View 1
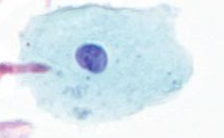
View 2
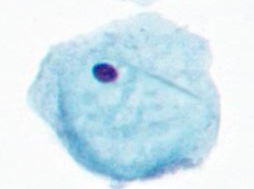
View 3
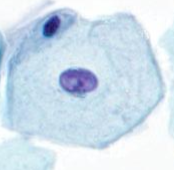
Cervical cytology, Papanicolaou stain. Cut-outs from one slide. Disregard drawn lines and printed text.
View 1: intermediate squamous cell(s)
View 2: superficial squamous cell(s)
View 3: intermediate squamous cell(s)